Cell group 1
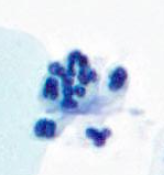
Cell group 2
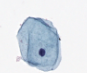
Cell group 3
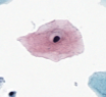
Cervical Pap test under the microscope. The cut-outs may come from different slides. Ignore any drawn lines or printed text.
Cell group 1: polymorphonuclear neutrophil(s)
Cell group 2: intermediate squamous cell(s)
Cell group 3: superficial squamous cell(s)